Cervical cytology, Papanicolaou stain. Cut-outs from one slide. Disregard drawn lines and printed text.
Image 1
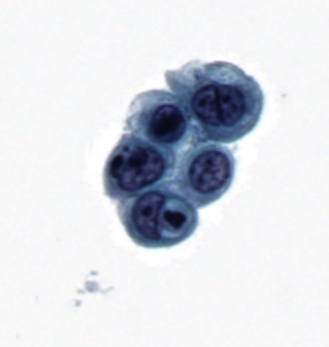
Read as HSIL.
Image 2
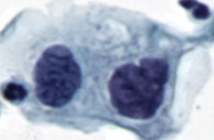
Seen here: low-grade squamous intraepithelial lesion (LSIL) (category: epithelial cell abnormality, squamous).
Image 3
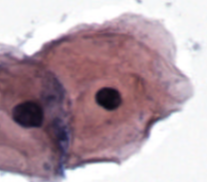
The finding here is superficial squamous cell(s).